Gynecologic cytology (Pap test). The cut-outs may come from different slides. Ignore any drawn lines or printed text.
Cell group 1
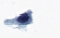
Interpretation: HSIL.
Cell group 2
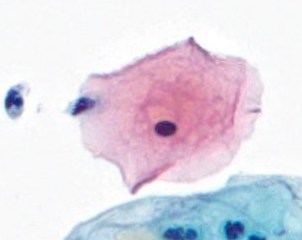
Superficial squamous cell(s).
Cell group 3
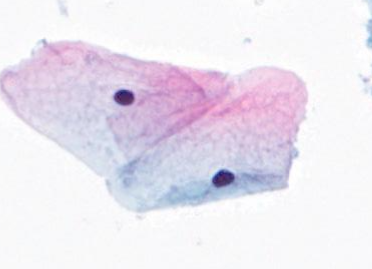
Read as superficial squamous cell(s).
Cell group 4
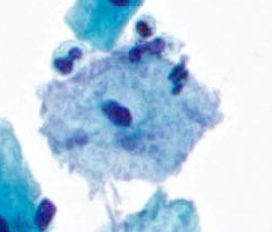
This shows Gardnerella vaginalis.
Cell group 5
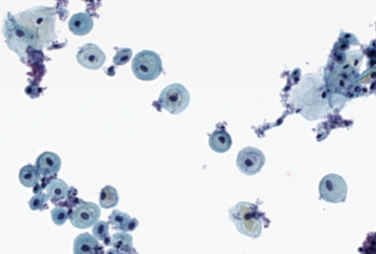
Parabasal cell(s). Category: normal cellular component.
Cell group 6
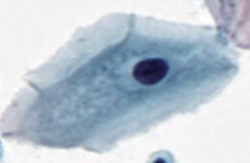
Superficial squamous cell(s). Category: normal cellular component.
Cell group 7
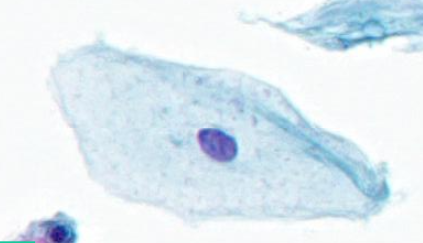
The finding here is intermediate squamous cell(s).
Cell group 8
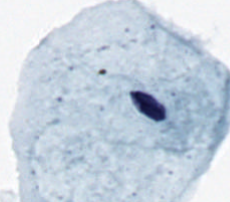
Seen here: superficial squamous cell(s) (category: normal cellular component).